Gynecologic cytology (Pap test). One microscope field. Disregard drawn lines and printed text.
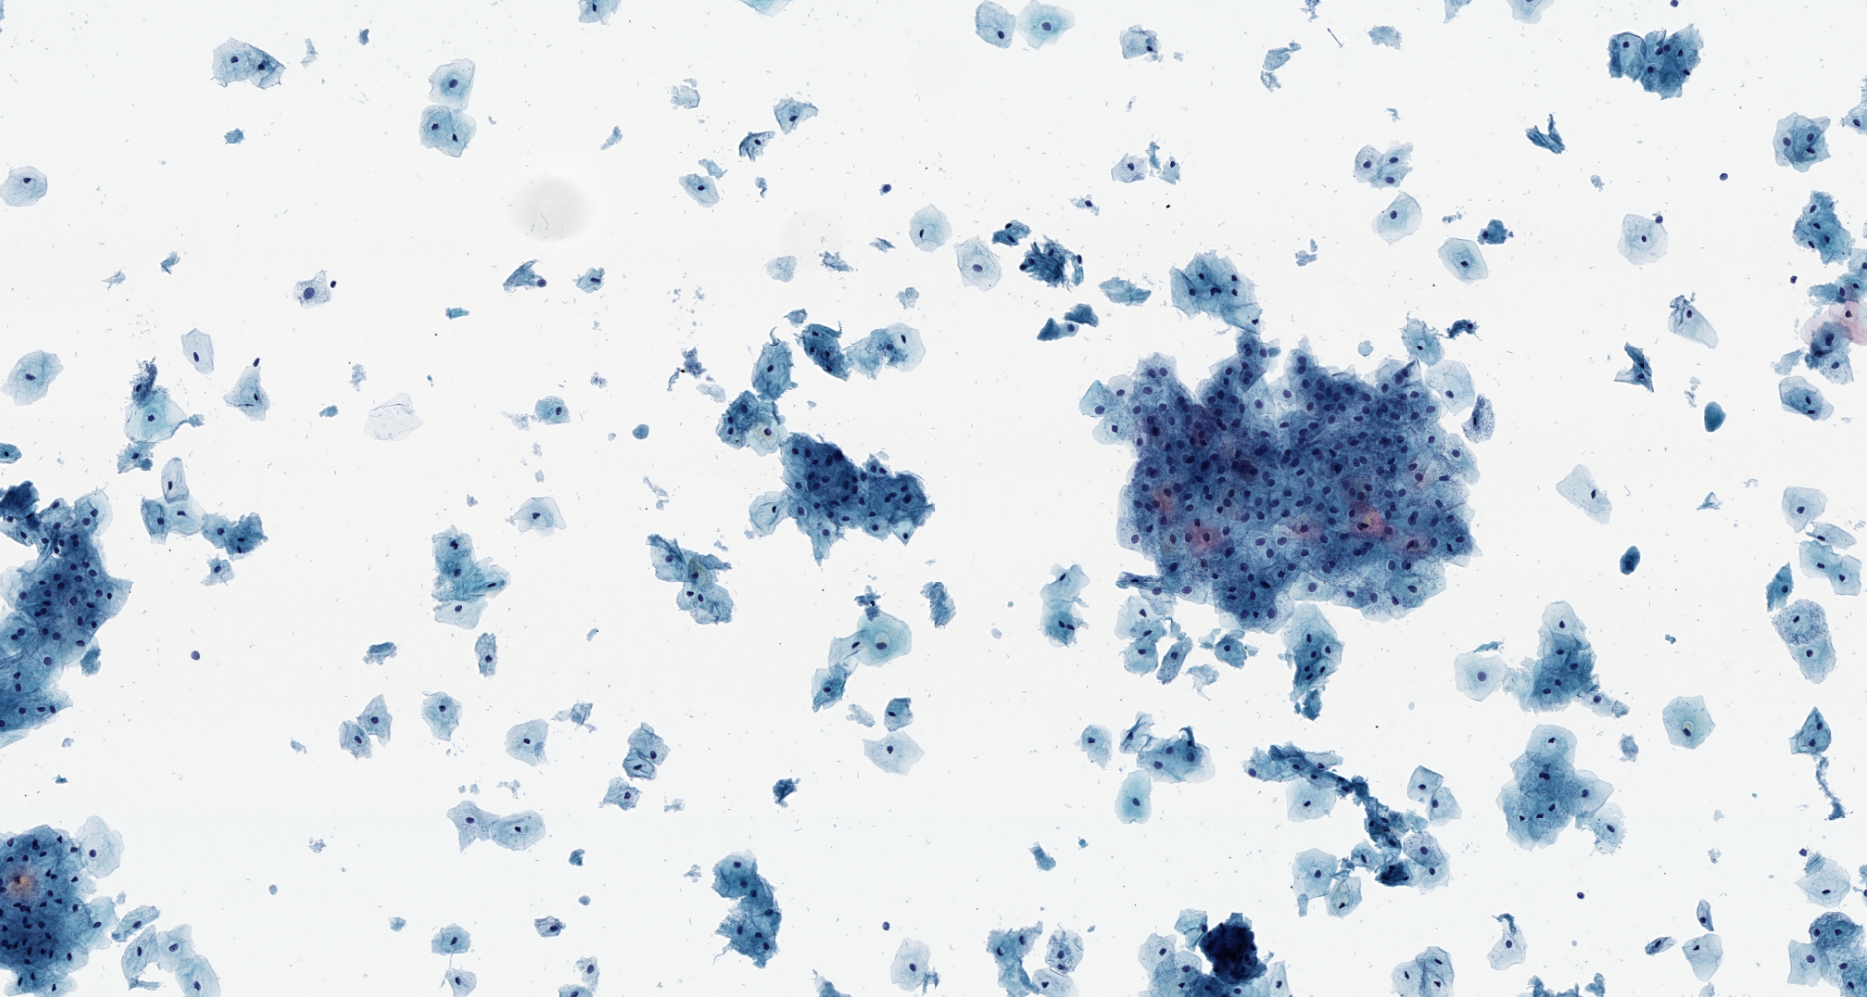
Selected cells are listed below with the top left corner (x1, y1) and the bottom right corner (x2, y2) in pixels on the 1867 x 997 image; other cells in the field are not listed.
- x1=905, y1=188, x2=1011, y2=317: intermediate squamous cell(s)
- x1=1306, y1=14, x2=1374, y2=70: Candida spp.
- x1=1480, y1=710, x2=1648, y2=885: superficial squamous cell(s)